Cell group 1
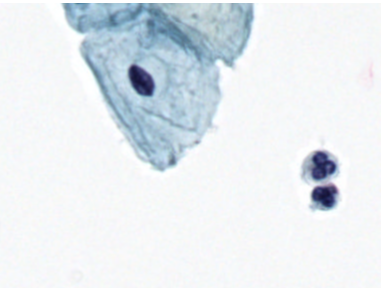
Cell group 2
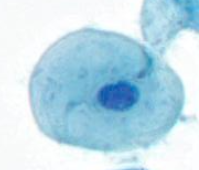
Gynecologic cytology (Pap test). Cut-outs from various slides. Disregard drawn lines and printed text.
{"cell_group_1": "intermediate squamous cell(s)", "cell_group_2": "intermediate squamous cell(s)"}